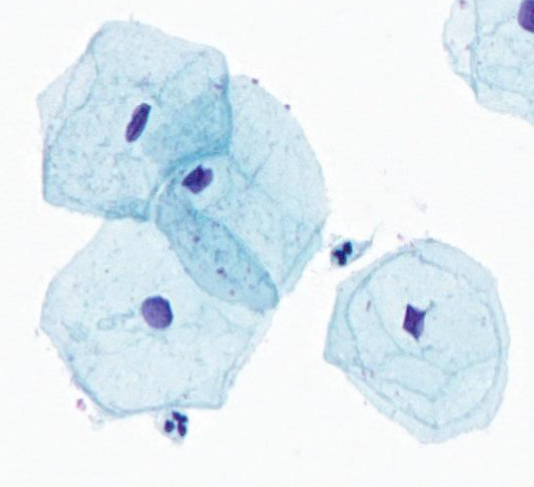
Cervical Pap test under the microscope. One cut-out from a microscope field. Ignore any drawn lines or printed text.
Intermediate squamous cell(s). Category: normal cellular component.